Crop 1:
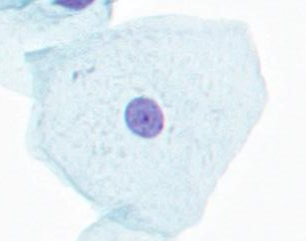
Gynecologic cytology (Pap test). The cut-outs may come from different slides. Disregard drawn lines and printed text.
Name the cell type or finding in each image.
This shows intermediate squamous cell(s).
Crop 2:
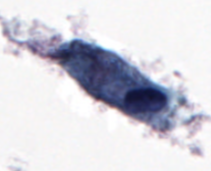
Endocervical glandular cell(s).
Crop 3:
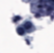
The finding here is cell(s) infected with herpes simplex virus (HSV).